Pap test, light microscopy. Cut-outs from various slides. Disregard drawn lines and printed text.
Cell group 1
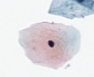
Finding: superficial squamous cell(s)
Category: normal cellular component
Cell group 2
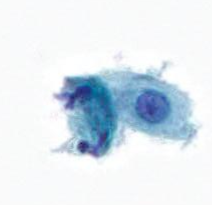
Finding: parabasal cell(s)
Category: normal cellular component
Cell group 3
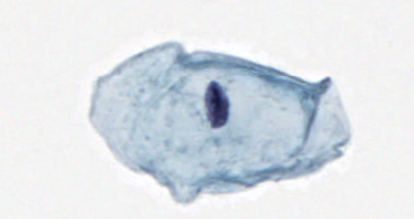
Finding: intermediate squamous cell(s)
Category: normal cellular component
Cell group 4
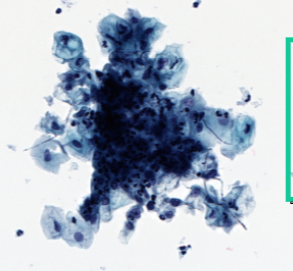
Finding: Candida spp.
Category: organism